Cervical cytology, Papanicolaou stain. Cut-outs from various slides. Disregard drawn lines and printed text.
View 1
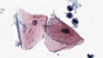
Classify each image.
Superficial squamous cell(s).
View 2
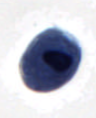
Basal cell(s). Category: normal cellular component.
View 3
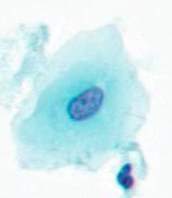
The finding here is intermediate squamous cell(s).
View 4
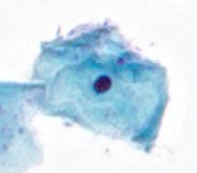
Superficial squamous cell(s).
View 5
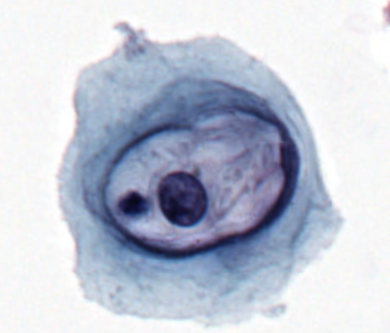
Low-grade squamous intraepithelial lesion (LSIL). Category: epithelial cell abnormality, squamous.
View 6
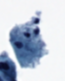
Gardnerella vaginalis.